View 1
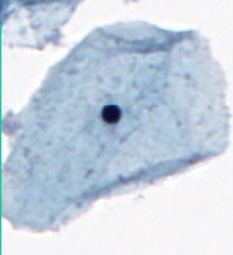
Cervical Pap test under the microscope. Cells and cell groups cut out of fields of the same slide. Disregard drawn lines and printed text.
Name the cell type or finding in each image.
Read as superficial squamous cell(s).
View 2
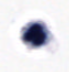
Polymorphonuclear neutrophil(s).
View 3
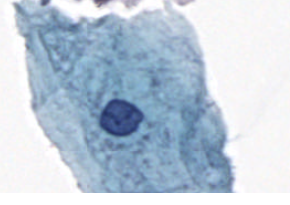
Read as intermediate squamous cell(s).
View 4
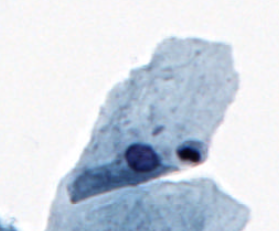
Interpretation: intermediate squamous cell(s).
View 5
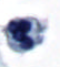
Interpretation: polymorphonuclear neutrophil(s).